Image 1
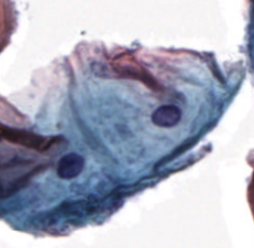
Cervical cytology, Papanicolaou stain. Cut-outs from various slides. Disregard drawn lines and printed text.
Finding: superficial squamous cell(s)
Category: normal cellular component
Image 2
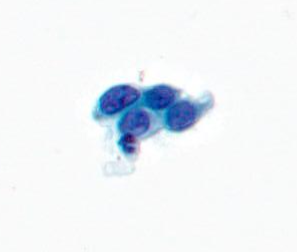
Finding: high-grade squamous intraepithelial lesion (HSIL)
Category: epithelial cell abnormality, squamous
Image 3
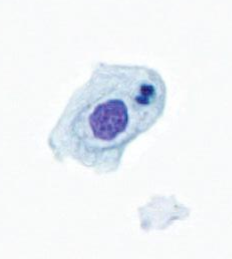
Finding: ASC-US
Category: epithelial cell abnormality, squamous
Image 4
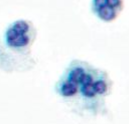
Finding: neutrophil(s)
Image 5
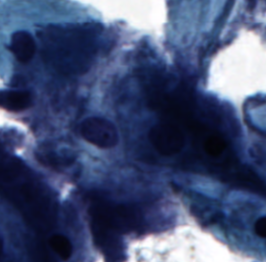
Finding: Gardnerella vaginalis (shift in flora suggestive of bacterial vaginosis)
Category: organism